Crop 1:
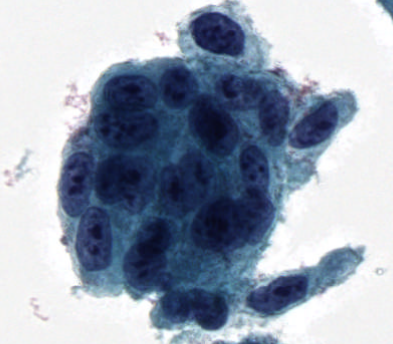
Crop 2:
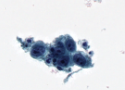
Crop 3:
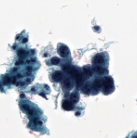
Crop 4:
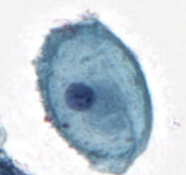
Gynecologic cytology (Pap test).
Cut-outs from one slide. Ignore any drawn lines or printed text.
{"crop_1": "HSIL", "crop_2": "HSIL", "crop_3": "HSIL", "crop_4": "squamous metaplasia"}